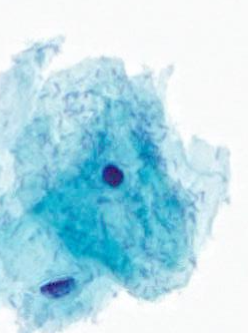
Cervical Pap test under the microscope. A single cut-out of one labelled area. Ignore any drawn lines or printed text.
{"finding": "superficial squamous cell(s)", "category": "normal cellular component"}